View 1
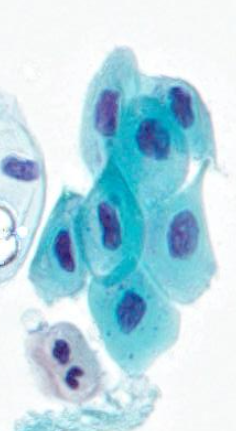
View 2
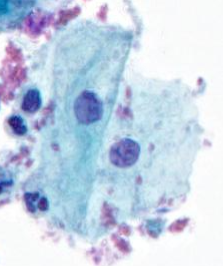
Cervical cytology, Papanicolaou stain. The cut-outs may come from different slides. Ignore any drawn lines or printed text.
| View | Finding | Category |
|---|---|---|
| 1 | squamous metaplasia | non-neoplastic finding |
| 2 | intermediate squamous cell(s) | normal cellular component |